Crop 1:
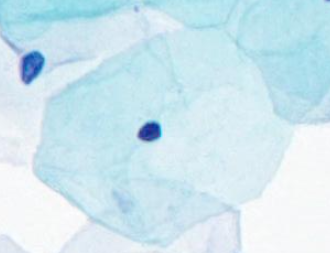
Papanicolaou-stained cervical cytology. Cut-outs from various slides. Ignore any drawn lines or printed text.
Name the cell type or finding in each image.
The finding here is superficial squamous cell(s).
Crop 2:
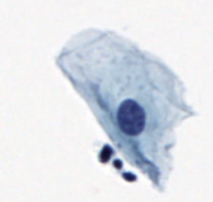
The finding here is intermediate squamous cell(s).
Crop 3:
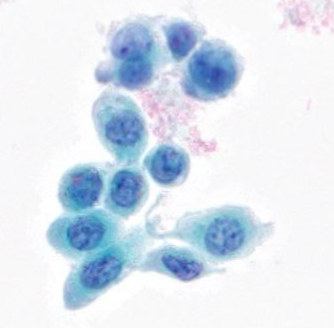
Seen here: high-grade squamous intraepithelial lesion (HSIL) (category: epithelial cell abnormality, squamous).
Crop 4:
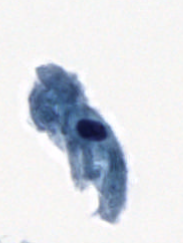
The finding here is intermediate squamous cell(s).
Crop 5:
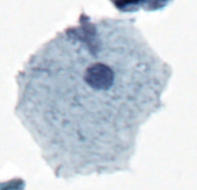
Intermediate squamous cell(s).
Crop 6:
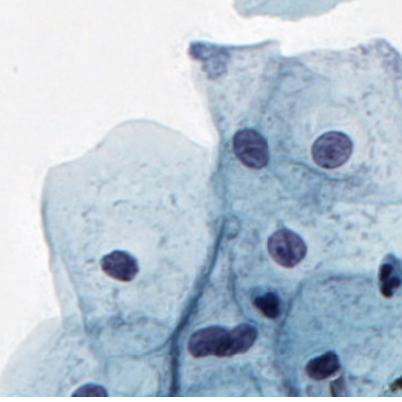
Read as intermediate squamous cell(s).
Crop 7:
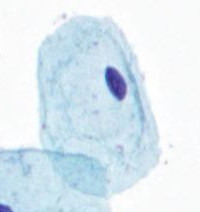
The finding here is intermediate squamous cell(s).
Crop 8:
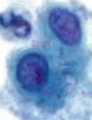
Atypical squamous cells, cannot exclude HSIL (ASC-H).